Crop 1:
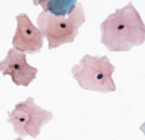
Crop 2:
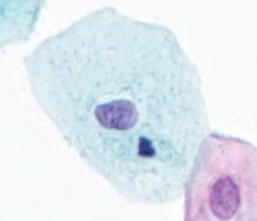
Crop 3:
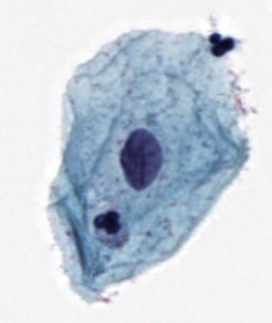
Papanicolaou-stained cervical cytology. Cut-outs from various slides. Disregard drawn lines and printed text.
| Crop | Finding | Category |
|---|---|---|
| 1 | superficial squamous cell(s) | normal cellular component |
| 2 | intermediate squamous cell(s) | normal cellular component |
| 3 | intermediate squamous cell(s) | normal cellular component |